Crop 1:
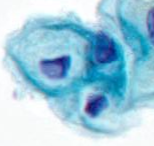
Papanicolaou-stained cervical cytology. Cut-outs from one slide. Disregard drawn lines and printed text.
The finding here is atypical squamous cells of undetermined significance (ASC-US).
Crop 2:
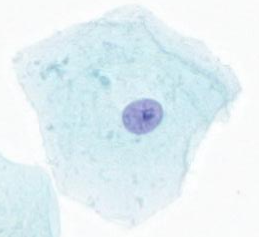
Intermediate squamous cell(s). Category: normal cellular component.
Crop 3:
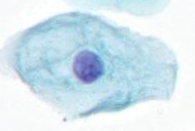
The finding here is atypical squamous cells of undetermined significance (ASC-US).
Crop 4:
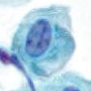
The finding here is atypical squamous cells of undetermined significance (ASC-US).
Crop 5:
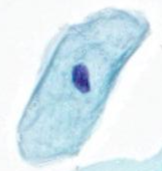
Intermediate squamous cell(s). Category: normal cellular component.
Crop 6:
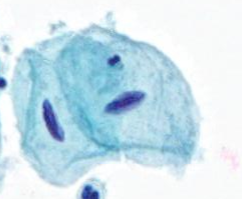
Superficial squamous cell(s). Category: normal cellular component.